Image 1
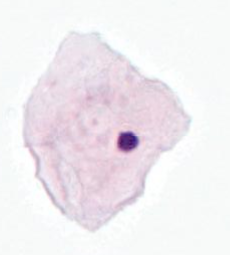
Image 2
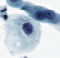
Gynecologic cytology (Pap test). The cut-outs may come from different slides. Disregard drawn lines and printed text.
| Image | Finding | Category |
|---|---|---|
| 1 | superficial squamous cell(s) | normal cellular component |
| 2 | squamous cell(s) with repair | non-neoplastic finding |